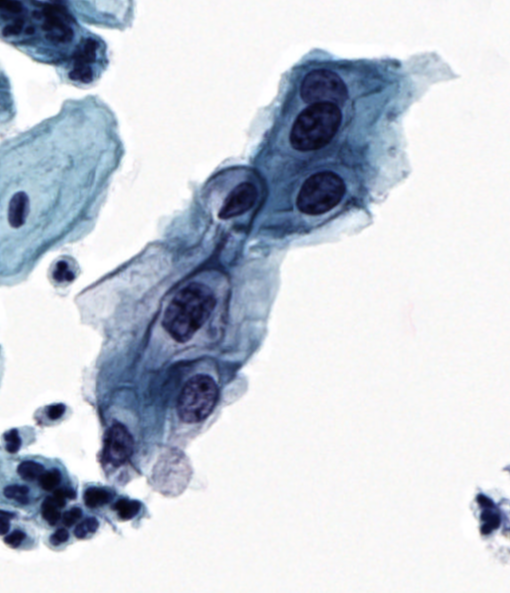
Cervical Pap test under the microscope.
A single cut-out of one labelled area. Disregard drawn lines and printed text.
{"finding": "LSIL", "category": "epithelial cell abnormality, squamous"}